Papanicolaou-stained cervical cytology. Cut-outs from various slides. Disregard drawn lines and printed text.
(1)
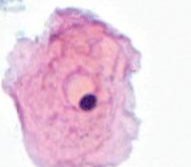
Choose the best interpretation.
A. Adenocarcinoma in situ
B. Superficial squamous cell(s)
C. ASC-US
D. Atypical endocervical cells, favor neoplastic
B. Superficial squamous cell(s)
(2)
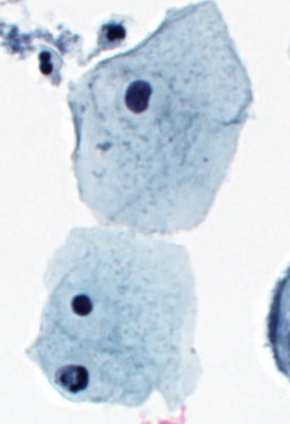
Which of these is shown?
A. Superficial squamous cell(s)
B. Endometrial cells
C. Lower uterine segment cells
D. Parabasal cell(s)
A. Superficial squamous cell(s)
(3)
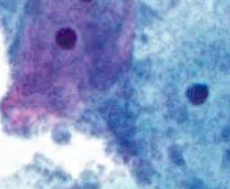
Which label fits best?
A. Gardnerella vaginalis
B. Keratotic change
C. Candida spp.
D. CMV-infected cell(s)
A. Gardnerella vaginalis